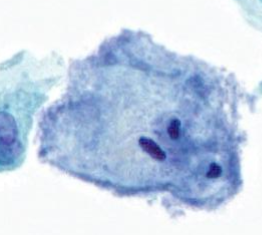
Cervical cytology, Papanicolaou stain.
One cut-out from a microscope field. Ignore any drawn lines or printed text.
{"finding": "Gardnerella vaginalis", "category": "organism"}